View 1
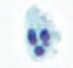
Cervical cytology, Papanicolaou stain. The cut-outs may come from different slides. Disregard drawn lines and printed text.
This shows neutrophil(s).
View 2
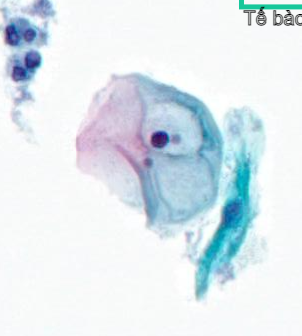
Read as superficial squamous cell(s).